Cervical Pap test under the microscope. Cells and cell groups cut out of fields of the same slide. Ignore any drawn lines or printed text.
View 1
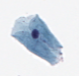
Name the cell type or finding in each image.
Intermediate squamous cell(s).
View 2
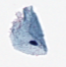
Seen here: intermediate squamous cell(s) (category: normal cellular component).
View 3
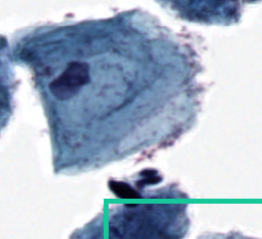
This shows intermediate squamous cell(s).
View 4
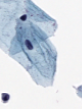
The finding here is intermediate squamous cell(s).
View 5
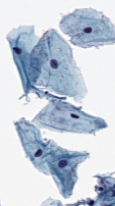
Intermediate squamous cell(s).
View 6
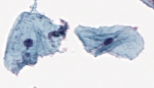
Read as intermediate squamous cell(s).
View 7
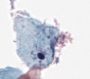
Intermediate squamous cell(s). Category: normal cellular component.
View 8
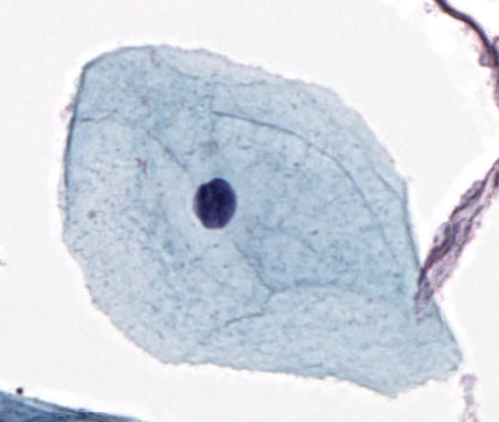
Intermediate squamous cell(s). Category: normal cellular component.